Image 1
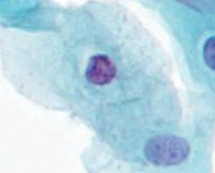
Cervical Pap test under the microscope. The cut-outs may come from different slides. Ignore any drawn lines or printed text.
Intermediate squamous cell(s).
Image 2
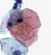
The finding here is superficial squamous cell(s).
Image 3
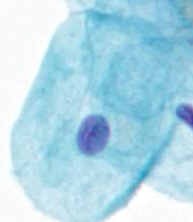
Interpretation: intermediate squamous cell(s).
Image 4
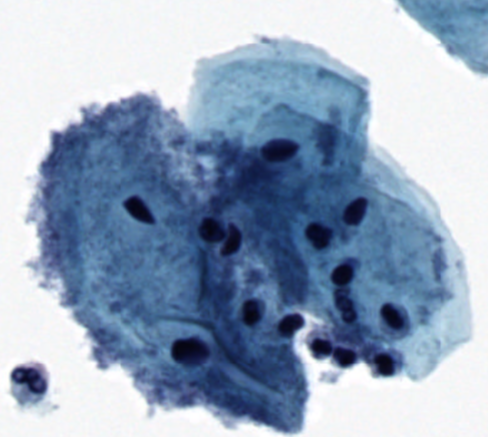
Gardnerella vaginalis.
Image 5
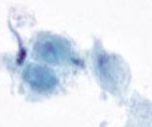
Read as Trichomonas vaginalis.
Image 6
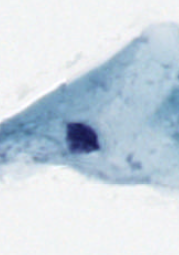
Read as intermediate squamous cell(s).